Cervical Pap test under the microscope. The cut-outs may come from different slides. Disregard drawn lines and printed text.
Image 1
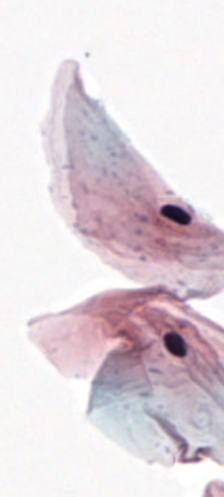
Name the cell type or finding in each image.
Read as superficial squamous cell(s).
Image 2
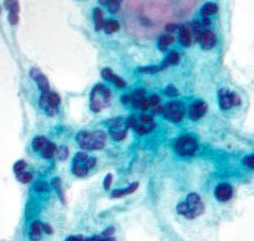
Polymorphonuclear neutrophil(s).
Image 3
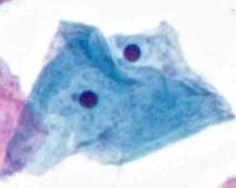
Interpretation: superficial squamous cell(s).
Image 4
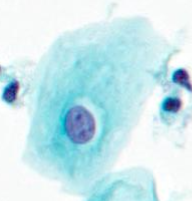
Seen here: intermediate squamous cell(s) (category: normal cellular component).